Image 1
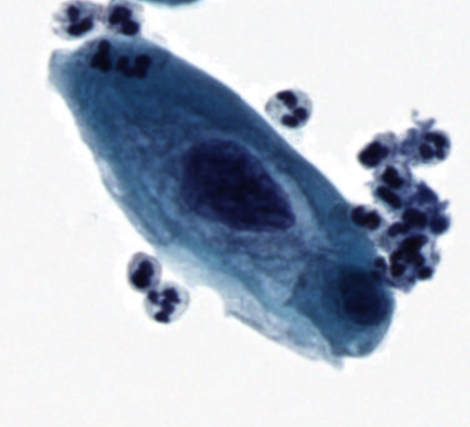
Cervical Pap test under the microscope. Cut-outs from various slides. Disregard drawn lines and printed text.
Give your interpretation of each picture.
This shows ASC-US.
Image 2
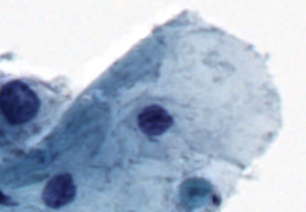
Intermediate squamous cell(s).